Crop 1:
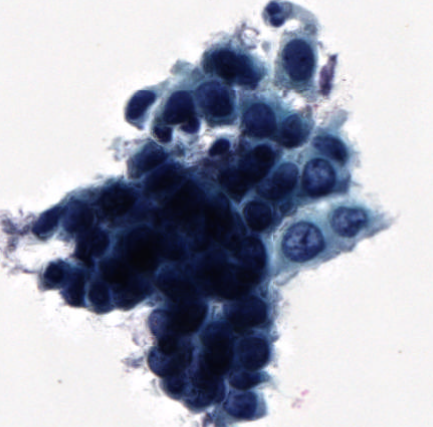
Papanicolaou-stained cervical cytology.
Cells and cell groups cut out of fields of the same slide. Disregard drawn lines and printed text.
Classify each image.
Atypical squamous cells, cannot exclude HSIL (ASC-H). Category: epithelial cell abnormality, squamous.
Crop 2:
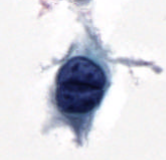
Read as HSIL.
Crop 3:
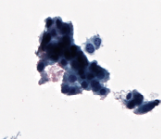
This shows atypical squamous cells, cannot exclude HSIL (ASC-H).